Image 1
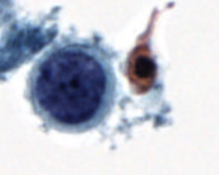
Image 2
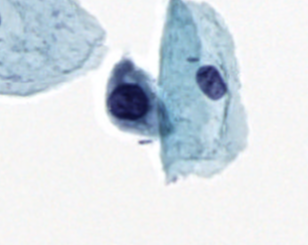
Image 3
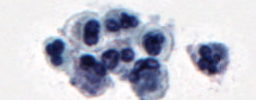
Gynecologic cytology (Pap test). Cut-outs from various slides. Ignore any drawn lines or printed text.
Image 1: HSIL
Image 2: parabasal cell(s)
Image 3: polymorphonuclear neutrophil(s)